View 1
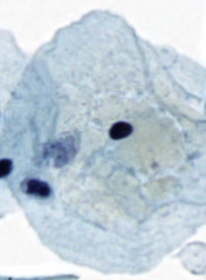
Cervical cytology, Papanicolaou stain.
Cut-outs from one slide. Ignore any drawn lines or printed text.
Finding: superficial squamous cell(s)
Category: normal cellular component
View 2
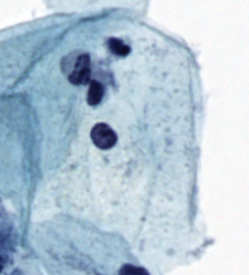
Finding: intermediate squamous cell(s)
Category: normal cellular component
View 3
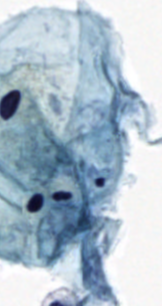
Finding: superficial squamous cell(s)
Category: normal cellular component